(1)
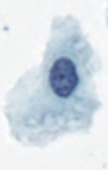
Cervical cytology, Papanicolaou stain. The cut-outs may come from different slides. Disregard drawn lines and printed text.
Finding: intermediate squamous cell(s)
Category: normal cellular component
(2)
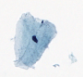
Finding: superficial squamous cell(s)
Category: normal cellular component
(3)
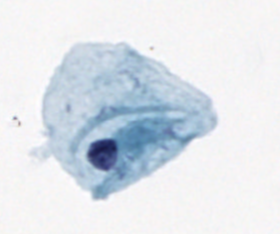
Finding: intermediate squamous cell(s)
Category: normal cellular component
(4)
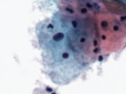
Finding: ASC-US
Category: epithelial cell abnormality, squamous